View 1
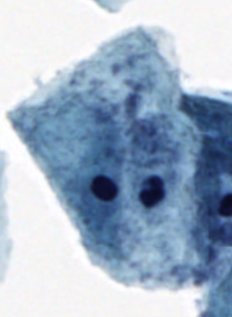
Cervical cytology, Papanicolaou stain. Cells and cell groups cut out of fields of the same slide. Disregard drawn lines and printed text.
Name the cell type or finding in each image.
Superficial squamous cell(s). Category: normal cellular component.
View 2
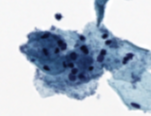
Read as Gardnerella vaginalis.
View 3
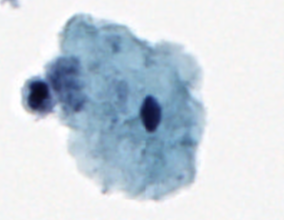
Read as superficial squamous cell(s).
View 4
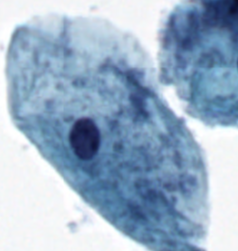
Interpretation: superficial squamous cell(s).
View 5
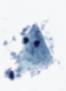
Seen here: Gardnerella vaginalis (category: organism).